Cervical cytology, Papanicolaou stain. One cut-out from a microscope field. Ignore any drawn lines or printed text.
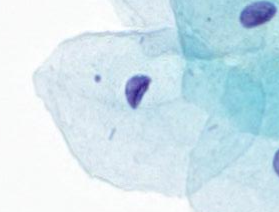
Intermediate squamous cell(s). Category: normal cellular component.